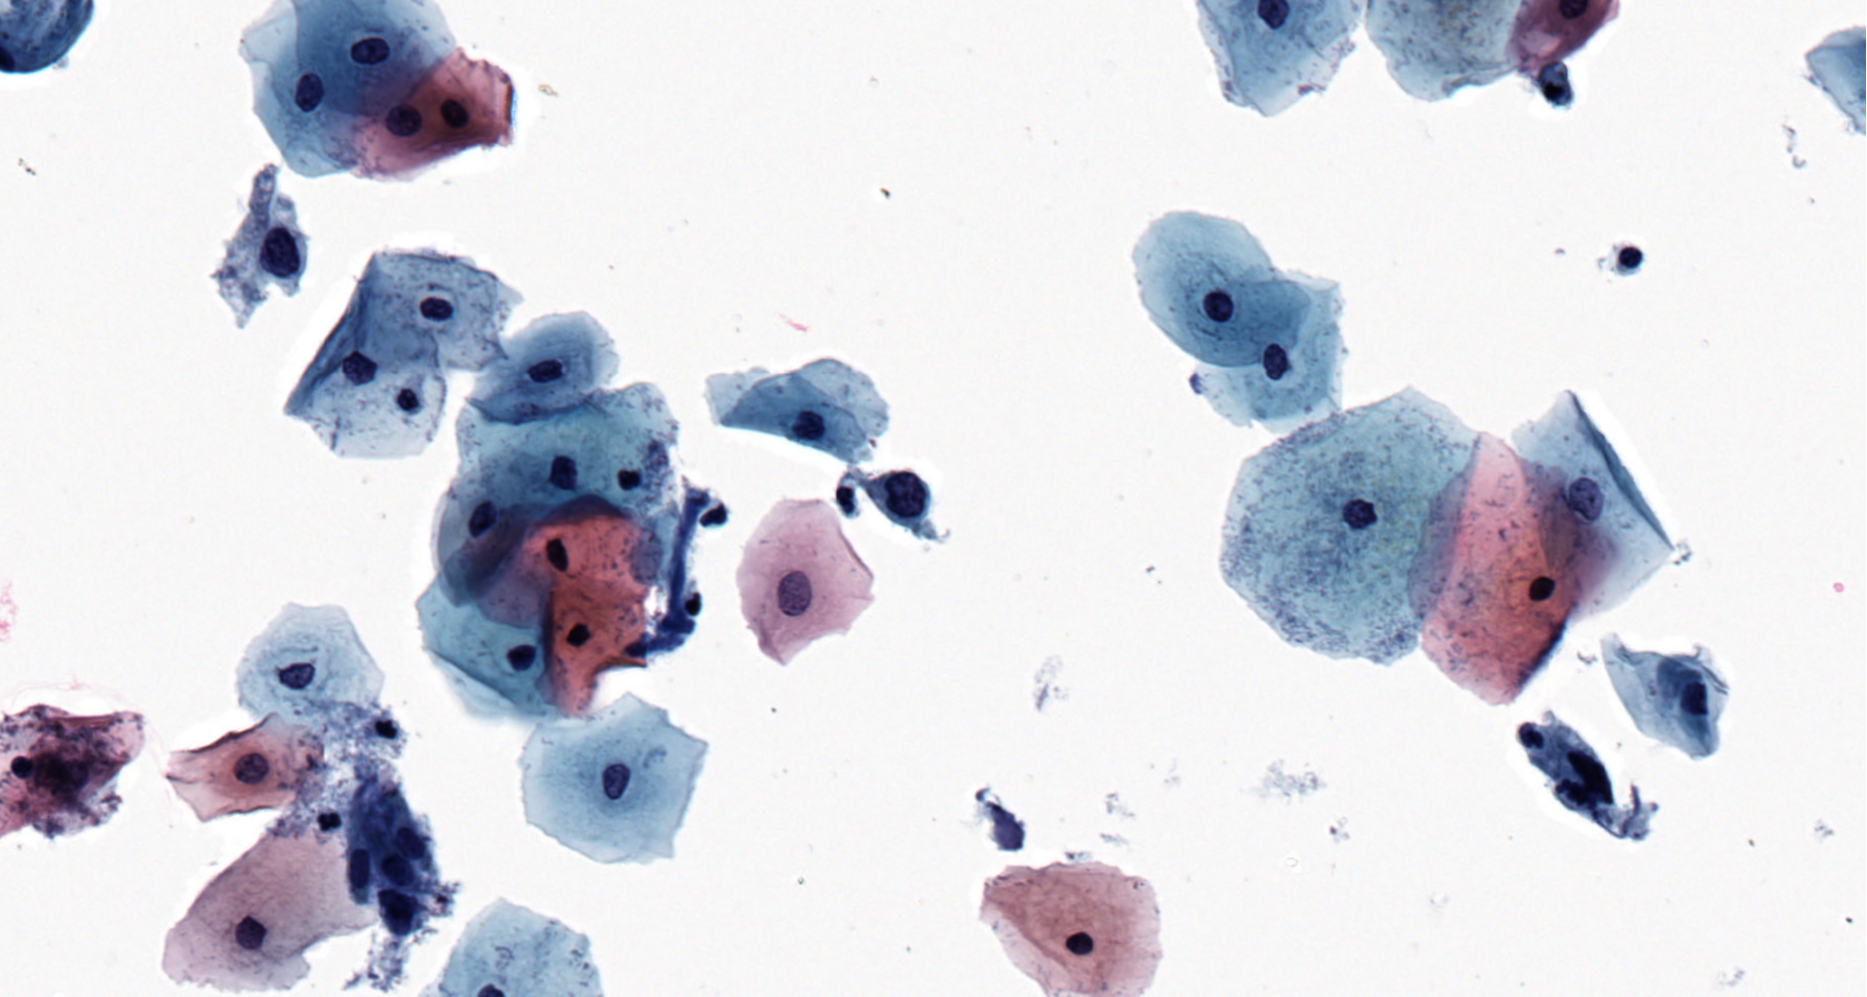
Cervical cytology, Papanicolaou stain.
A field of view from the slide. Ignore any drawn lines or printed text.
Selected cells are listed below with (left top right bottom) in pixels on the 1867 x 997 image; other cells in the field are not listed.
- (196 128 347 337): low-grade squamous intraepithelial lesion (LSIL)
- (301 740 477 971): endocervical glandular cell(s)
- (813 436 975 559): HSIL